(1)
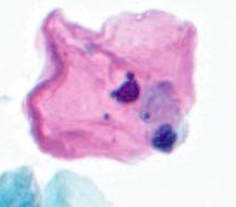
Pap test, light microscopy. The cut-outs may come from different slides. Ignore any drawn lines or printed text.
Superficial squamous cell(s). Category: normal cellular component.
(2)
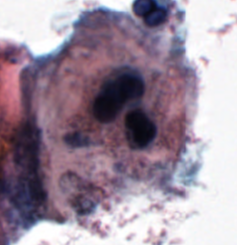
Seen here: Gardnerella vaginalis (shift in flora suggestive of bacterial vaginosis) (category: organism).
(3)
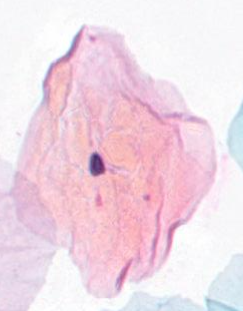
Superficial squamous cell(s). Category: normal cellular component.
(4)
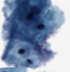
Interpretation: Gardnerella vaginalis (shift in flora suggestive of bacterial vaginosis).
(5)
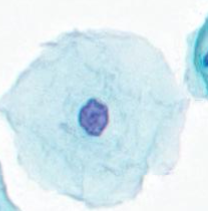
This shows intermediate squamous cell(s).